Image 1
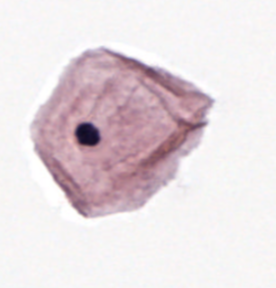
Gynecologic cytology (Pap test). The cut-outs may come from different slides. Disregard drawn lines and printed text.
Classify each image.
The finding here is superficial squamous cell(s).
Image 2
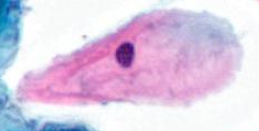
Superficial squamous cell(s). Category: normal cellular component.
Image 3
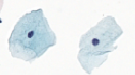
Intermediate squamous cell(s). Category: normal cellular component.
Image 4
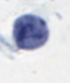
Interpretation: lymphocyte(s).
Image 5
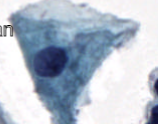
Interpretation: intermediate squamous cell(s).
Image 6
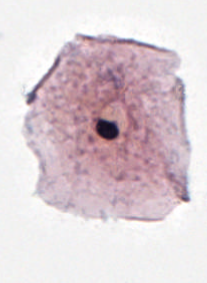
The finding here is superficial squamous cell(s).